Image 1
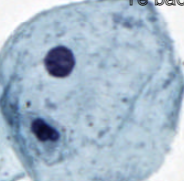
Gynecologic cytology (Pap test).
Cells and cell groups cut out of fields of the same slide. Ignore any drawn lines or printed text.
Seen here: intermediate squamous cell(s) (category: normal cellular component).
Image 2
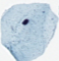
Superficial squamous cell(s).
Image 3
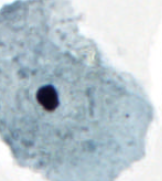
Seen here: superficial squamous cell(s) (category: normal cellular component).
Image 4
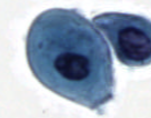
Parabasal cell(s).
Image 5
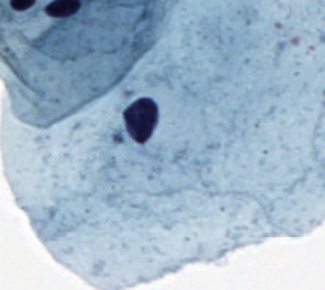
Interpretation: intermediate squamous cell(s).
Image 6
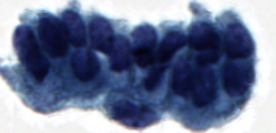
This shows endocervical glandular cell(s).